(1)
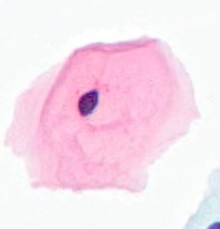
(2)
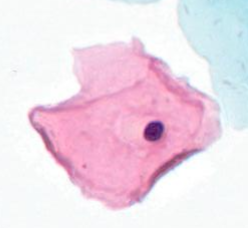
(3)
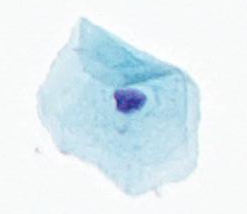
Gynecologic cytology (Pap test).
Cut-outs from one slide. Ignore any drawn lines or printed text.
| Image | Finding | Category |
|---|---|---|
| 1 | superficial squamous cell(s) | normal cellular component |
| 2 | superficial squamous cell(s) | normal cellular component |
| 3 | intermediate squamous cell(s) | normal cellular component |